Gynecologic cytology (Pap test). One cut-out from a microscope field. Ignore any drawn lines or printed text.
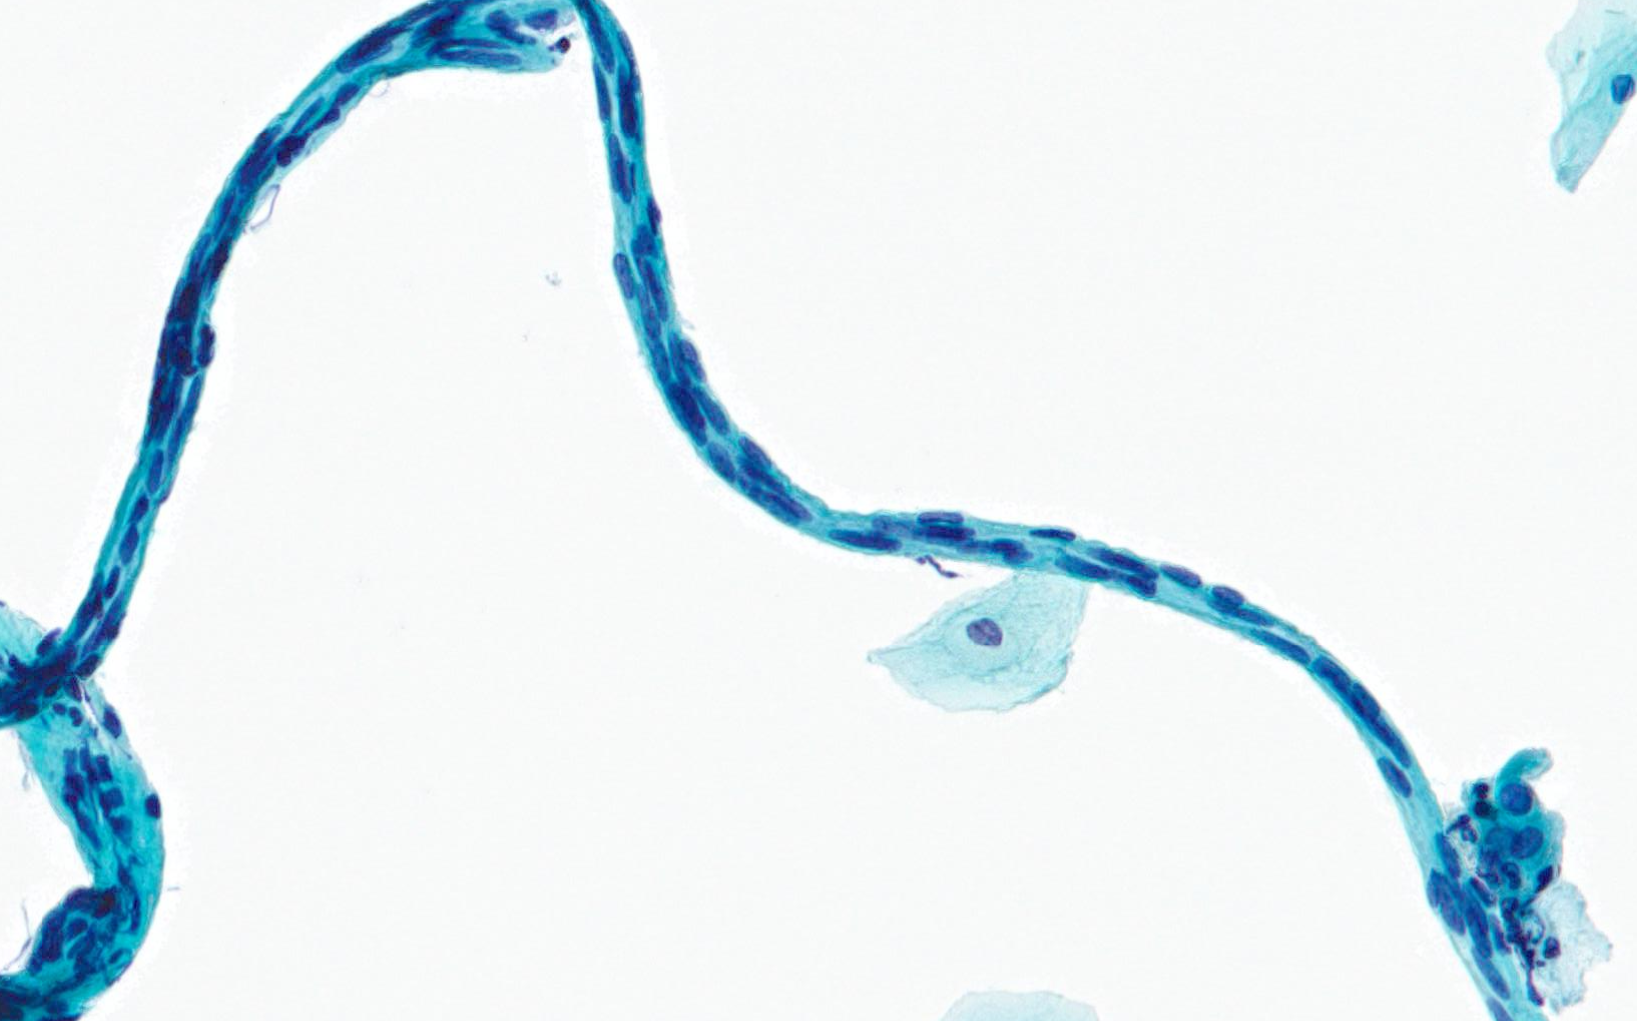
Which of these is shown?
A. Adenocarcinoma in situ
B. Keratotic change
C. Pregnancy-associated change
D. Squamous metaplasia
D. Squamous metaplasia